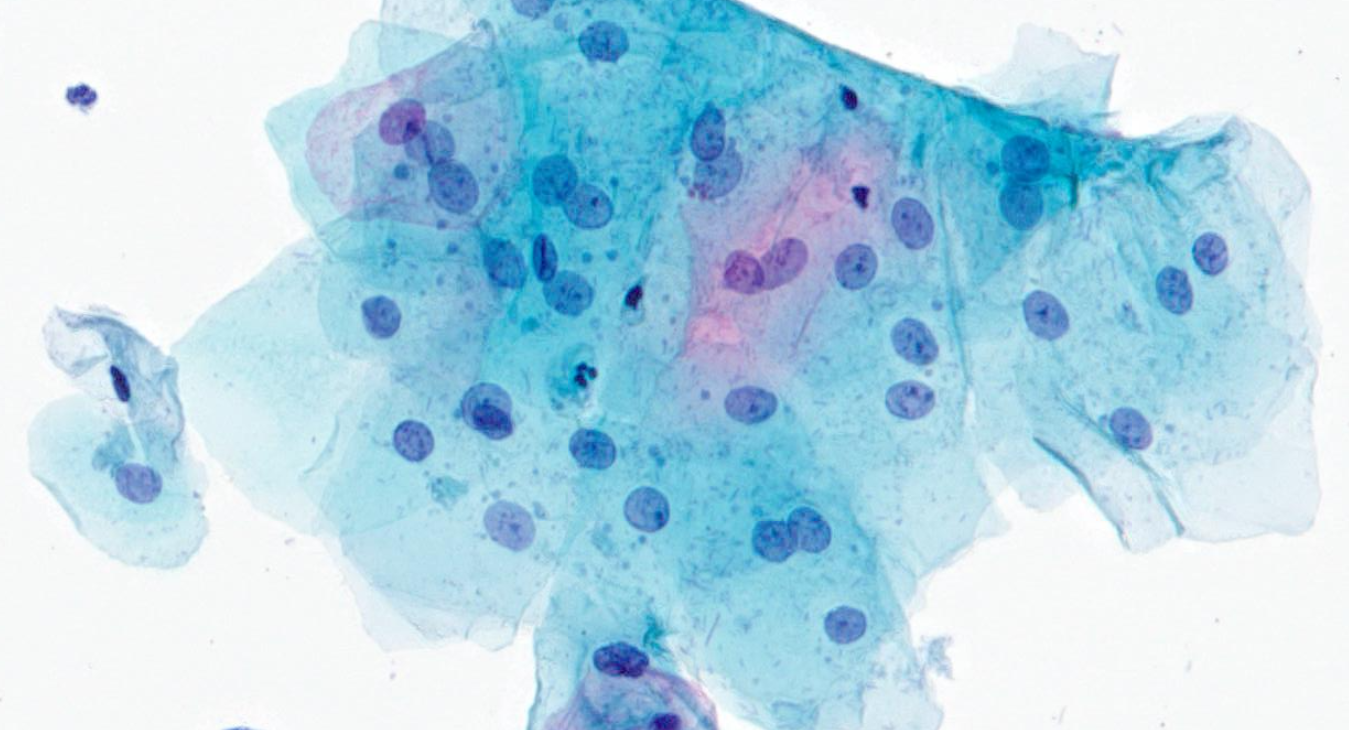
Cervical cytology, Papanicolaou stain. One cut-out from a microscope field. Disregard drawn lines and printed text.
Finding: intermediate squamous cell(s)
Category: normal cellular component